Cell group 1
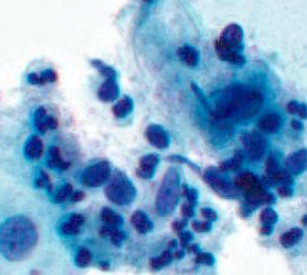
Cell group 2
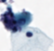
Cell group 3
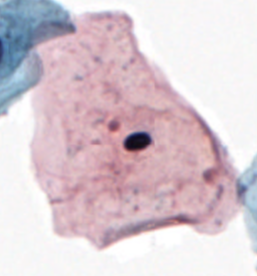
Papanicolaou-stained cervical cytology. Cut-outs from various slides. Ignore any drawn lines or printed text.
Cell group 1: intermediate squamous cell(s)
Cell group 2: squamous metaplasia
Cell group 3: superficial squamous cell(s)